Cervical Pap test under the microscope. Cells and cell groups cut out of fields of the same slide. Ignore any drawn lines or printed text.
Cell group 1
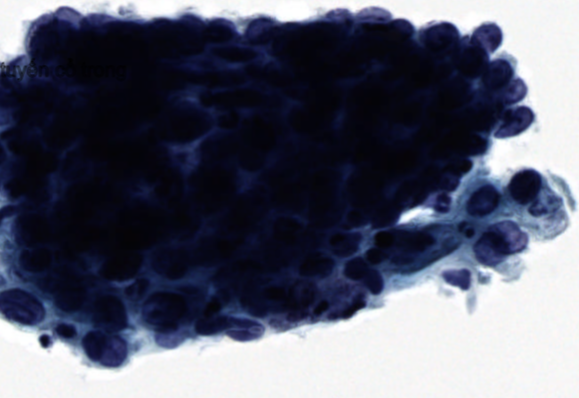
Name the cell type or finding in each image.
Read as atypical squamous cells, cannot exclude HSIL (ASC-H).
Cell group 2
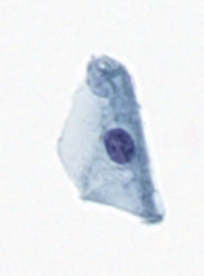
Seen here: intermediate squamous cell(s) (category: normal cellular component).
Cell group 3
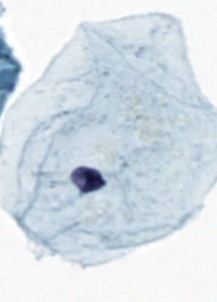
Intermediate squamous cell(s).
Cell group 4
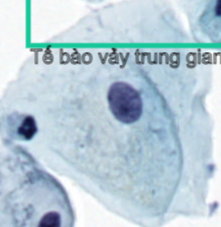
This shows intermediate squamous cell(s).
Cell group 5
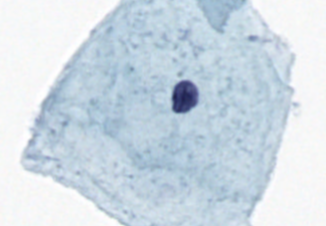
Seen here: intermediate squamous cell(s) (category: normal cellular component).
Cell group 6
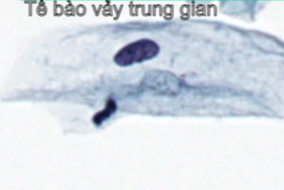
Read as intermediate squamous cell(s).